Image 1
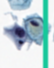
Cervical cytology, Papanicolaou stain.
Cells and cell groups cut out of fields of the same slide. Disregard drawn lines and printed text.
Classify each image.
Interpretation: LSIL.
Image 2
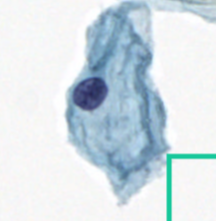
Intermediate squamous cell(s).
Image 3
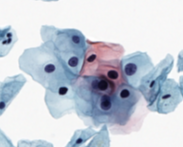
Read as atypical squamous cells of undetermined significance (ASC-US).